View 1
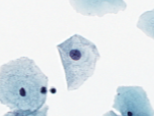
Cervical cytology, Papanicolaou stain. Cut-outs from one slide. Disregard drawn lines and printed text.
Finding: intermediate squamous cell(s)
Category: normal cellular component
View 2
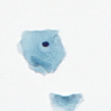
Finding: superficial squamous cell(s)
Category: normal cellular component
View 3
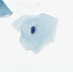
Finding: superficial squamous cell(s)
Category: normal cellular component
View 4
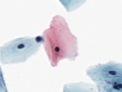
Finding: superficial squamous cell(s)
Category: normal cellular component
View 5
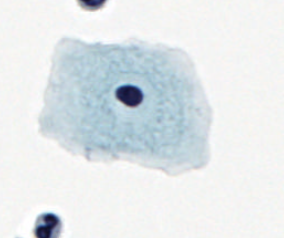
Finding: superficial squamous cell(s)
Category: normal cellular component